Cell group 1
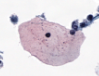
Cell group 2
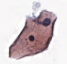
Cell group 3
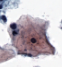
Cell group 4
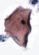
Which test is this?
Cervical Pap test under the microscope.
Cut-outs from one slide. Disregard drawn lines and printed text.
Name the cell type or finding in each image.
Cell group 1: superficial squamous cell(s)
Cell group 2: superficial squamous cell(s)
Cell group 3: superficial squamous cell(s)
Cell group 4: superficial squamous cell(s)